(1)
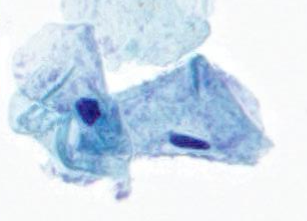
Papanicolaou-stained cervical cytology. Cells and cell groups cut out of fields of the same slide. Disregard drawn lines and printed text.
Finding: atypical squamous cells of undetermined significance (ASC-US)
Category: epithelial cell abnormality, squamous
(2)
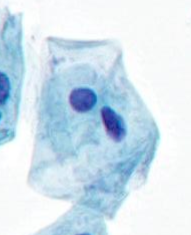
Finding: atypical squamous cells of undetermined significance (ASC-US)
Category: epithelial cell abnormality, squamous
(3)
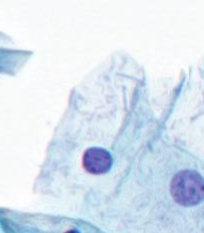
Finding: LSIL
Category: epithelial cell abnormality, squamous
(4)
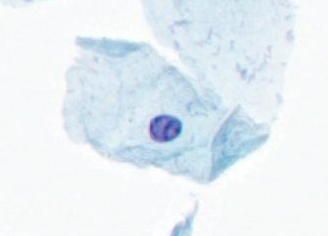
Finding: atypical squamous cells of undetermined significance (ASC-US)
Category: epithelial cell abnormality, squamous
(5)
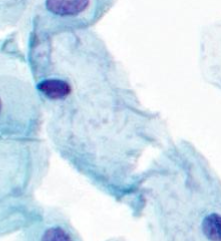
Finding: atypical squamous cells of undetermined significance (ASC-US)
Category: epithelial cell abnormality, squamous
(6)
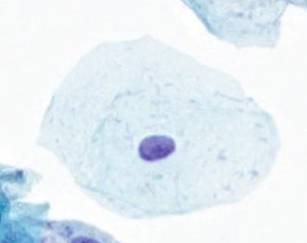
Finding: atypical squamous cells of undetermined significance (ASC-US)
Category: epithelial cell abnormality, squamous